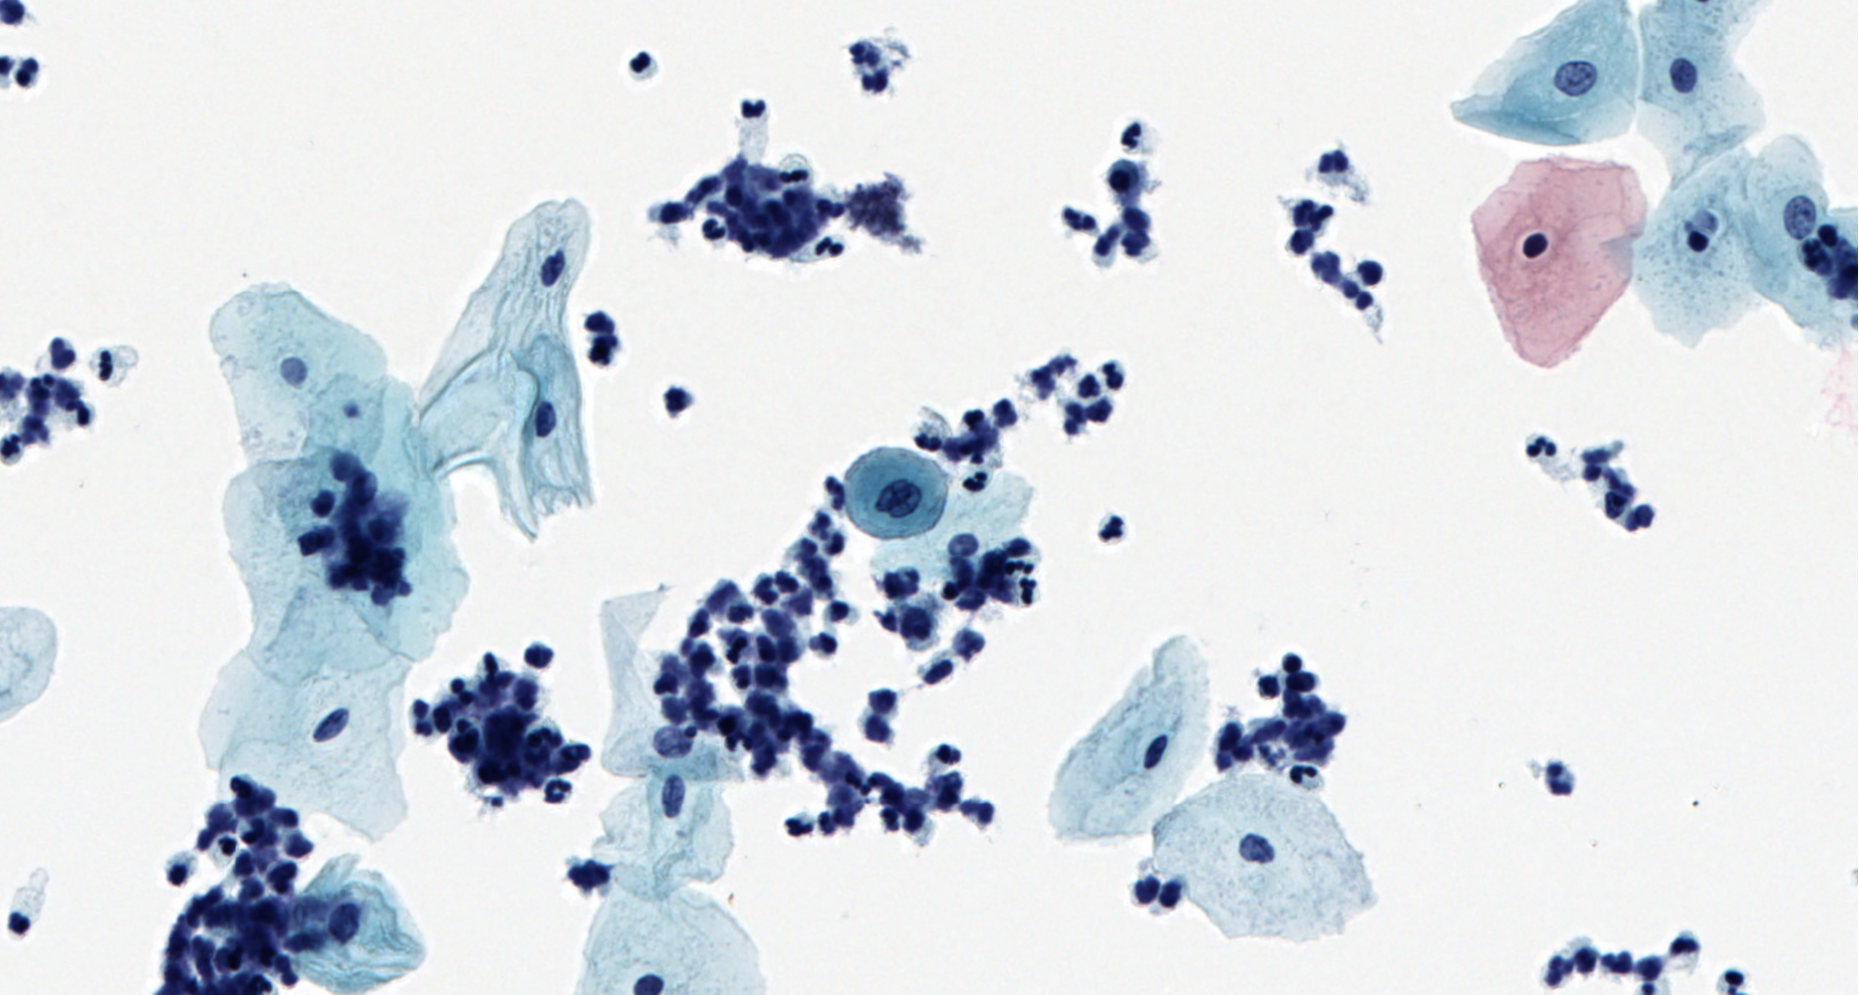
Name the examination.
Papanicolaou-stained cervical cytology.
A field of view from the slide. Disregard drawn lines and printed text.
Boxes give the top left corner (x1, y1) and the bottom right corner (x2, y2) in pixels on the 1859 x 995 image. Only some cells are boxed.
1. Intermediate squamous cell(s): x1=137, y1=182, x2=441, y2=560
2. Intermediate squamous cell(s): x1=271, y1=831, x2=435, y2=995
3. Parabasal cell(s): x1=810, y1=420, x2=976, y2=577
4. Intermediate squamous cell(s): x1=1118, y1=765, x2=1415, y2=955
5. Intermediate squamous cell(s): x1=1431, y1=0, x2=1752, y2=138
6. Intermediate squamous cell(s): x1=1636, y1=134, x2=1848, y2=418